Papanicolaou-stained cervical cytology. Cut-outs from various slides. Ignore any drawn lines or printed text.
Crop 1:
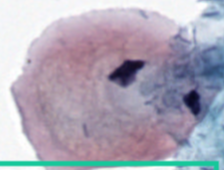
Finding: superficial squamous cell(s)
Category: normal cellular component
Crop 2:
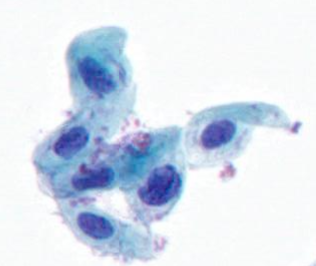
Finding: ASC-H
Category: epithelial cell abnormality, squamous
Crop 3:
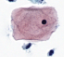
Finding: superficial squamous cell(s)
Category: normal cellular component
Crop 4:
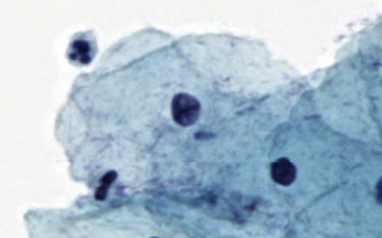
Finding: intermediate squamous cell(s)
Category: normal cellular component